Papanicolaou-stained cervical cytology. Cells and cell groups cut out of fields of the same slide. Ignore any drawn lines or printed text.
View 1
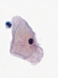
Finding: superficial squamous cell(s)
Category: normal cellular component
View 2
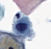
Finding: HSIL
Category: epithelial cell abnormality, squamous
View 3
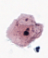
Finding: superficial squamous cell(s)
Category: normal cellular component
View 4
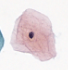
Finding: superficial squamous cell(s)
Category: normal cellular component
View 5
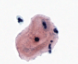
Finding: superficial squamous cell(s)
Category: normal cellular component
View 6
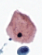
Finding: superficial squamous cell(s)
Category: normal cellular component
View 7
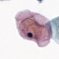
Finding: superficial squamous cell(s)
Category: normal cellular component
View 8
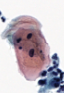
Finding: superficial squamous cell(s)
Category: normal cellular component